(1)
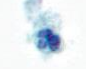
Cervical cytology, Papanicolaou stain.
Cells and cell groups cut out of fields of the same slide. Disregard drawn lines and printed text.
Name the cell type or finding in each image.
Polymorphonuclear neutrophil(s).
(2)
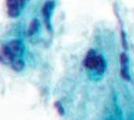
Polymorphonuclear neutrophil(s).
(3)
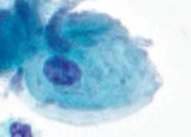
Interpretation: intermediate squamous cell(s).
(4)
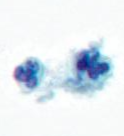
Interpretation: polymorphonuclear neutrophil(s).